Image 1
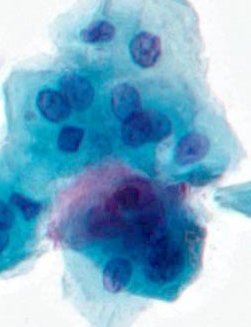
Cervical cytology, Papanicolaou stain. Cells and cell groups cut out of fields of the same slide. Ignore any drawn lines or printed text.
Finding: intermediate squamous cell(s)
Category: normal cellular component
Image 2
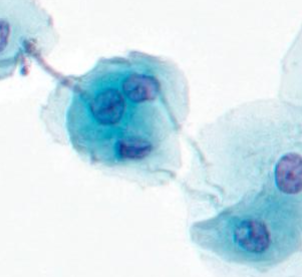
Finding: Candida spp.
Category: organism